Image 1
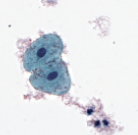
Papanicolaou-stained cervical cytology.
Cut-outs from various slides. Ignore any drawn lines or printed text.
Finding: squamous metaplasia
Category: non-neoplastic finding
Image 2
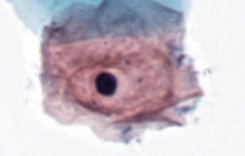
Finding: superficial squamous cell(s)
Category: normal cellular component
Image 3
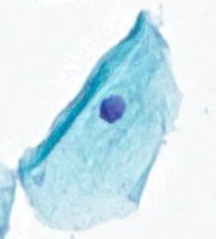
Finding: intermediate squamous cell(s)
Category: normal cellular component
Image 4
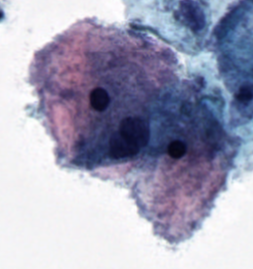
Finding: superficial squamous cell(s)
Category: normal cellular component
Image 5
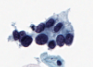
Finding: high-grade squamous intraepithelial lesion (HSIL)
Category: epithelial cell abnormality, squamous